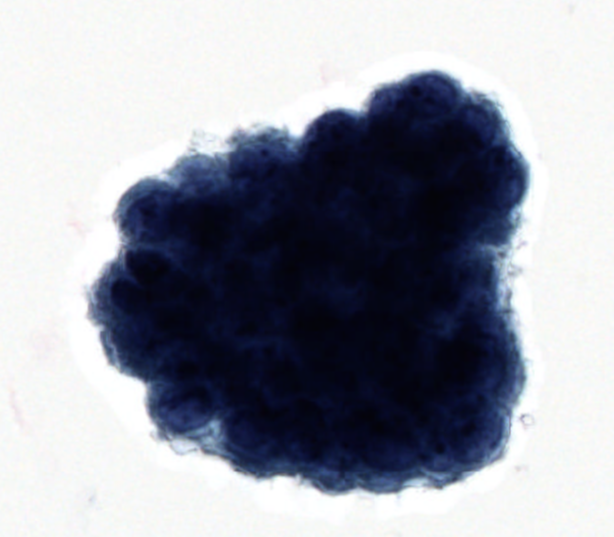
Cervical Pap test under the microscope.
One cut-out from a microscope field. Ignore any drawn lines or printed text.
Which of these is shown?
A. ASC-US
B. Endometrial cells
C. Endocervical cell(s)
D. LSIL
B. Endometrial cells